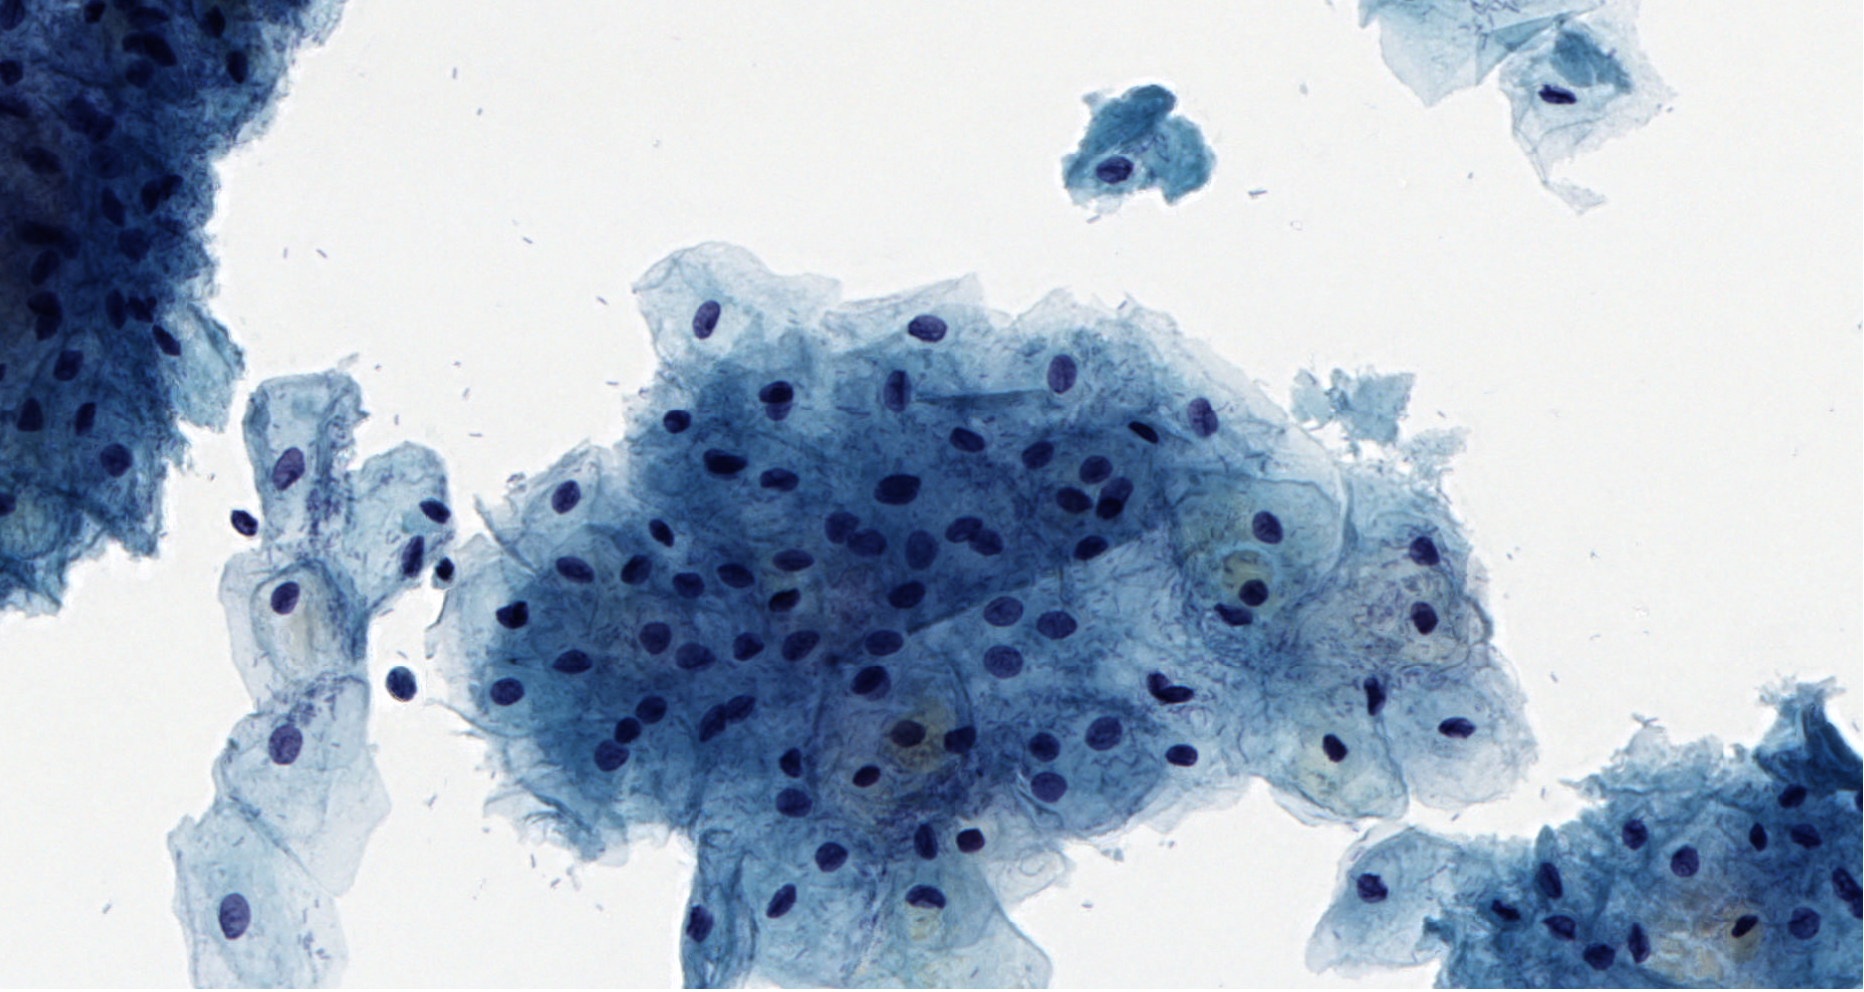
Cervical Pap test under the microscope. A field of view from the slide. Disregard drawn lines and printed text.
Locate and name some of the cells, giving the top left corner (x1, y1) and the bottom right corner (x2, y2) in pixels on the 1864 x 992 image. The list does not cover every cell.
1. Intermediate squamous cell(s): x1=198, y1=524, x2=416, y2=903